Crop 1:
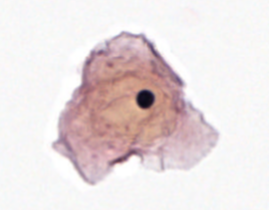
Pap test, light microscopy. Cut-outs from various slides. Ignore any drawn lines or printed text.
Finding: superficial squamous cell(s)
Category: normal cellular component
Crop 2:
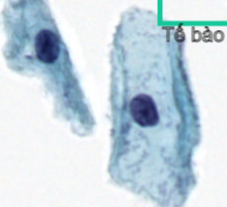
Finding: intermediate squamous cell(s)
Category: normal cellular component
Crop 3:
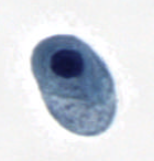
Finding: parabasal cell(s)
Category: normal cellular component
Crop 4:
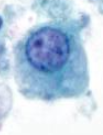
Finding: atypical squamous cells, cannot exclude HSIL (ASC-H)
Category: epithelial cell abnormality, squamous